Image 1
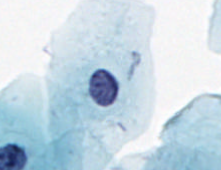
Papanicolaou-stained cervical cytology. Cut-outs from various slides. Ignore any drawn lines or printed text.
{"finding": "intermediate squamous cell(s)", "category": "normal cellular component"}
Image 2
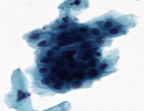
{"finding": "HSIL", "category": "epithelial cell abnormality, squamous"}
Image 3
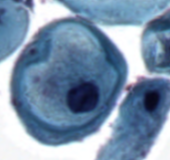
{"finding": "ASC-US", "category": "epithelial cell abnormality, squamous"}